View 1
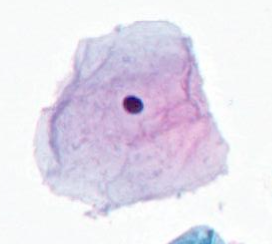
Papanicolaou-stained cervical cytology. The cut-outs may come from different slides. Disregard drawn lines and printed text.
{"finding": "superficial squamous cell(s)", "category": "normal cellular component"}
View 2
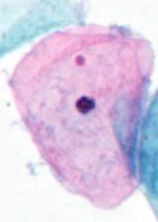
{"finding": "superficial squamous cell(s)", "category": "normal cellular component"}
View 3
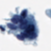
{"finding": "endocervical cell(s)", "category": "normal cellular component"}
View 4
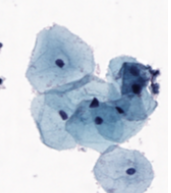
{"finding": "intermediate squamous cell(s)", "category": "normal cellular component"}
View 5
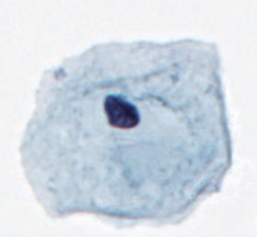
{"finding": "intermediate squamous cell(s)", "category": "normal cellular component"}